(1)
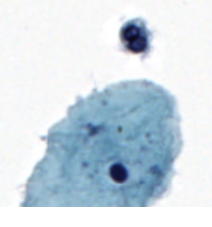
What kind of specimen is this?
Cervical cytology, Papanicolaou stain.
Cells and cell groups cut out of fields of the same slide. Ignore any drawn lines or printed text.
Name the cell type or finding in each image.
Seen here: superficial squamous cell(s) (category: normal cellular component).
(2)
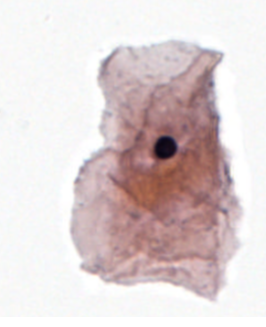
Interpretation: superficial squamous cell(s).
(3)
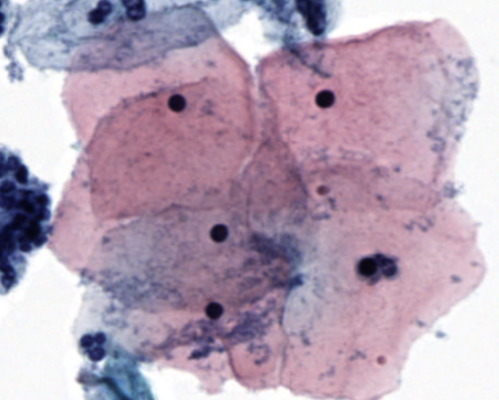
This shows superficial squamous cell(s).
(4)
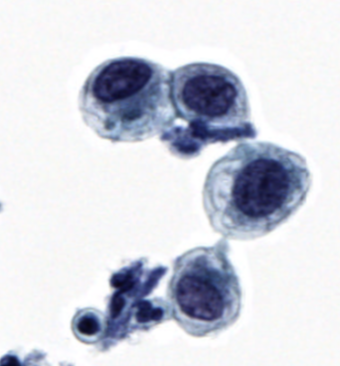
Interpretation: atypical squamous cells, cannot exclude HSIL (ASC-H).
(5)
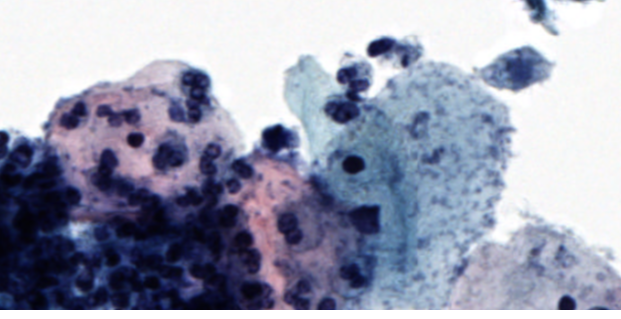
Shift in flora suggestive of bacterial vaginosis. Category: organism.
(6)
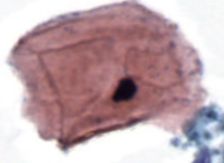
Interpretation: superficial squamous cell(s).
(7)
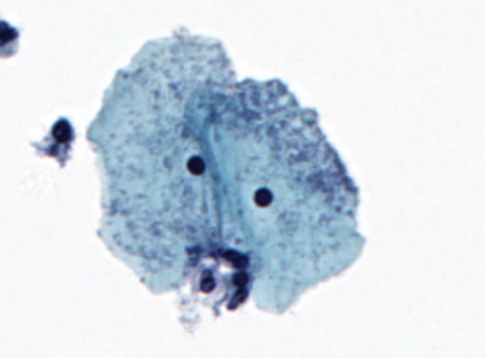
Interpretation: shift in flora suggestive of bacterial vaginosis.
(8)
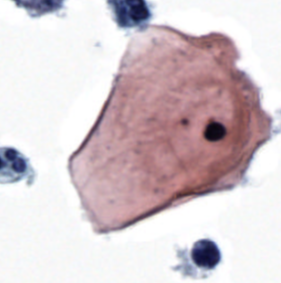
Read as superficial squamous cell(s).